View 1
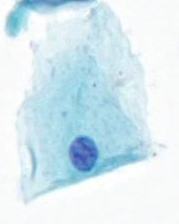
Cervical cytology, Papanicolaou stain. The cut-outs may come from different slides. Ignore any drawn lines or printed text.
Finding: intermediate squamous cell(s)
Category: normal cellular component
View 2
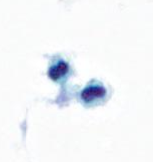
Finding: polymorphonuclear neutrophil(s)